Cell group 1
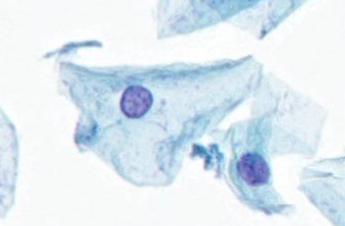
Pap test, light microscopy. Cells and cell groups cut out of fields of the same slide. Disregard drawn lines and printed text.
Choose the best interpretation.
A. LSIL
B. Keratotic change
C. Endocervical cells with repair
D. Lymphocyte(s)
A. LSIL
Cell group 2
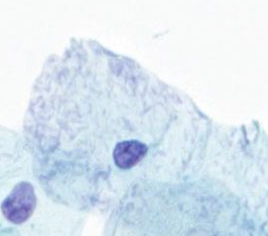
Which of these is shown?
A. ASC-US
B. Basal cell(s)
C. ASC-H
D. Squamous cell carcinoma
A. ASC-US